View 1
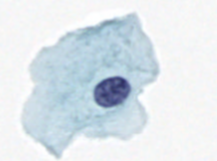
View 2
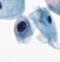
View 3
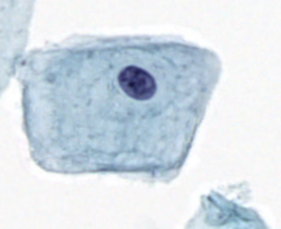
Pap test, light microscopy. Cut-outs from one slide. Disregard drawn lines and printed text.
{"view_1": "intermediate squamous cell(s)", "view_2": "LSIL", "view_3": "intermediate squamous cell(s)"}